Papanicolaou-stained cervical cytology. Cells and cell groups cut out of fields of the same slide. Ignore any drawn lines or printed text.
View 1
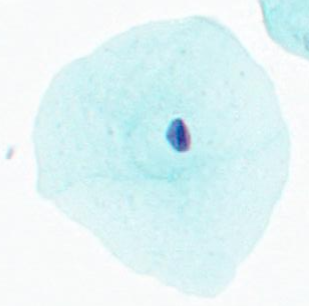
{"finding": "superficial squamous cell(s)", "category": "normal cellular component"}
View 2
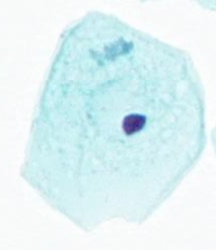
{"finding": "superficial squamous cell(s)", "category": "normal cellular component"}
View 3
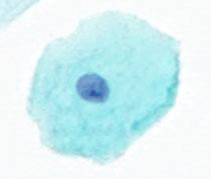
{"finding": "intermediate squamous cell(s)", "category": "normal cellular component"}
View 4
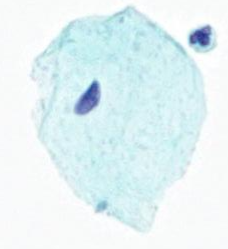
{"finding": "superficial squamous cell(s)", "category": "normal cellular component"}
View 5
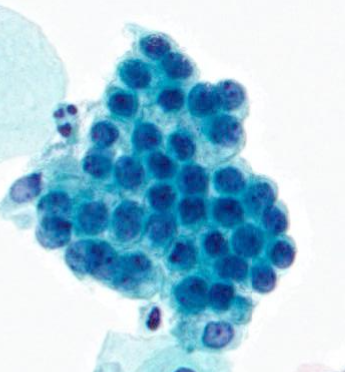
{"finding": "endocervical cell(s)", "category": "normal cellular component"}
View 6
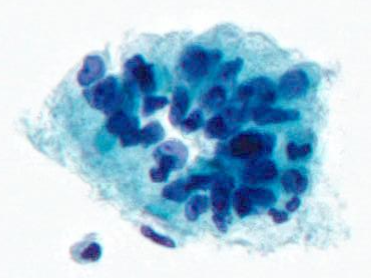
{"finding": "endocervical cell(s)", "category": "normal cellular component"}